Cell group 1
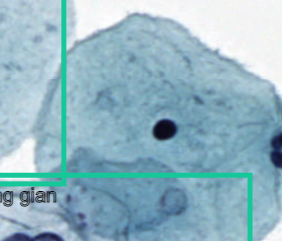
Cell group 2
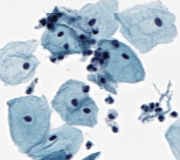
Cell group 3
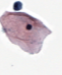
Papanicolaou-stained cervical cytology.
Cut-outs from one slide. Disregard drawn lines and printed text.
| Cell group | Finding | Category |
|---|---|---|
| 1 | intermediate squamous cell(s) | normal cellular component |
| 2 | intermediate squamous cell(s) | normal cellular component |
| 3 | superficial squamous cell(s) | normal cellular component |